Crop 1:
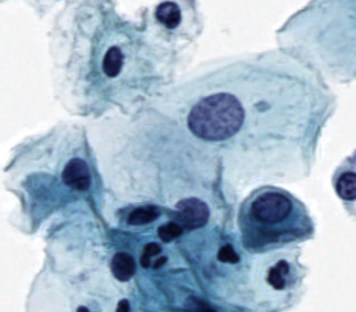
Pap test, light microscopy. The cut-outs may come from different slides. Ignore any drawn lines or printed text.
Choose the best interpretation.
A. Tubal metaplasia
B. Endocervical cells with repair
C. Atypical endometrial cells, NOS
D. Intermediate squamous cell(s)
D. Intermediate squamous cell(s)
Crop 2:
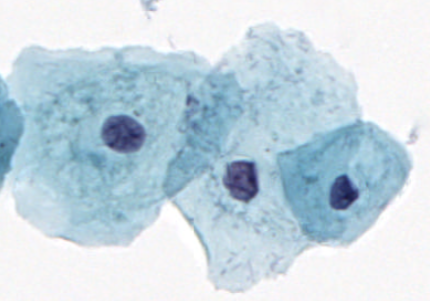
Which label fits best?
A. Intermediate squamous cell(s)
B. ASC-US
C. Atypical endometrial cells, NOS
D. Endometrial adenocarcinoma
A. Intermediate squamous cell(s)